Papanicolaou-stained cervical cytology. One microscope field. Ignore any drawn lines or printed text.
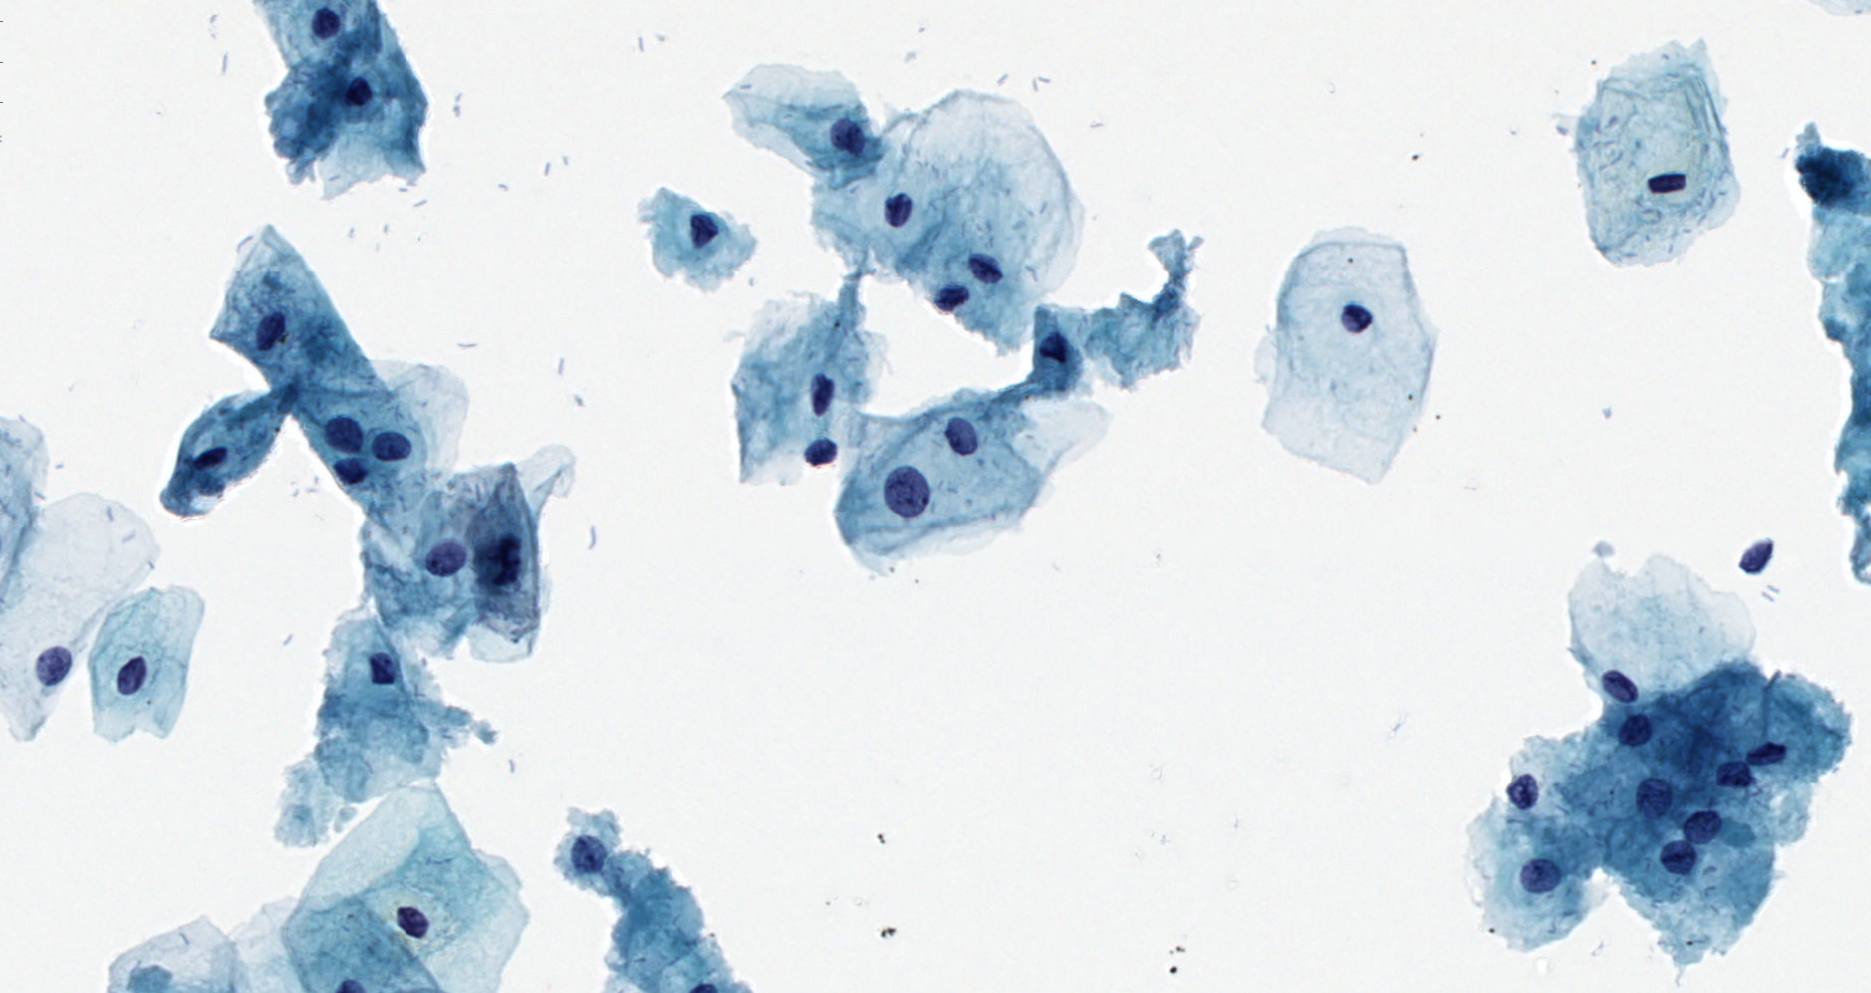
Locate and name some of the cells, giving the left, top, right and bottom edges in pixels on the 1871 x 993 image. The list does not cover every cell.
Superficial squamous cell(s) at left=1247, top=172, right=1474, bottom=518